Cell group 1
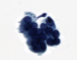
Papanicolaou-stained cervical cytology.
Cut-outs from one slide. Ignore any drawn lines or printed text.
Read as endocervical cell(s).
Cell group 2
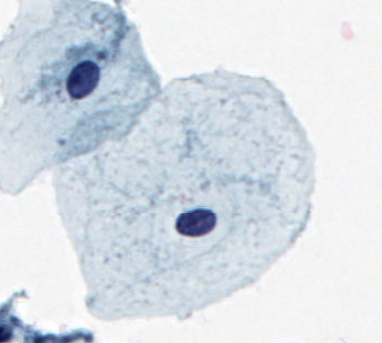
Intermediate squamous cell(s). Category: normal cellular component.
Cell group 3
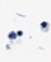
Neutrophil(s).
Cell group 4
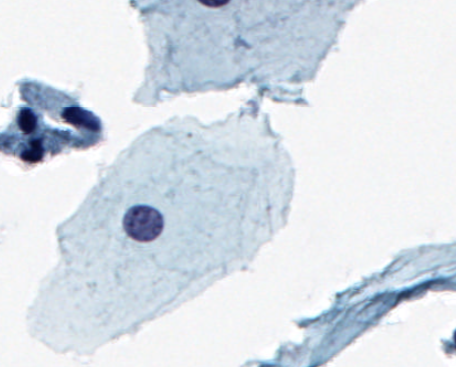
This shows intermediate squamous cell(s).
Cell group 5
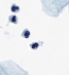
This shows neutrophil(s).
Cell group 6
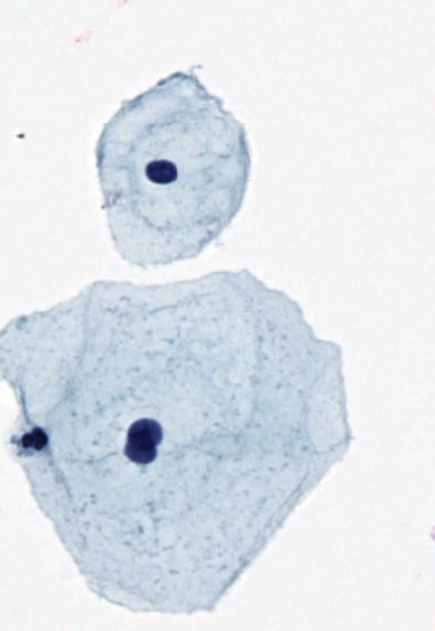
Intermediate squamous cell(s).